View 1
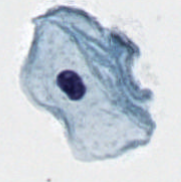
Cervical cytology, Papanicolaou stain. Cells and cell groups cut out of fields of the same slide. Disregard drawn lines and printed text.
Interpretation: superficial squamous cell(s).
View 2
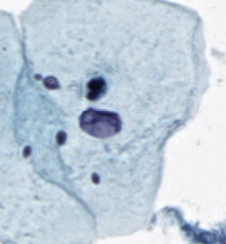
The finding here is intermediate squamous cell(s).
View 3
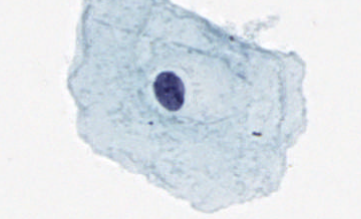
Seen here: intermediate squamous cell(s) (category: normal cellular component).